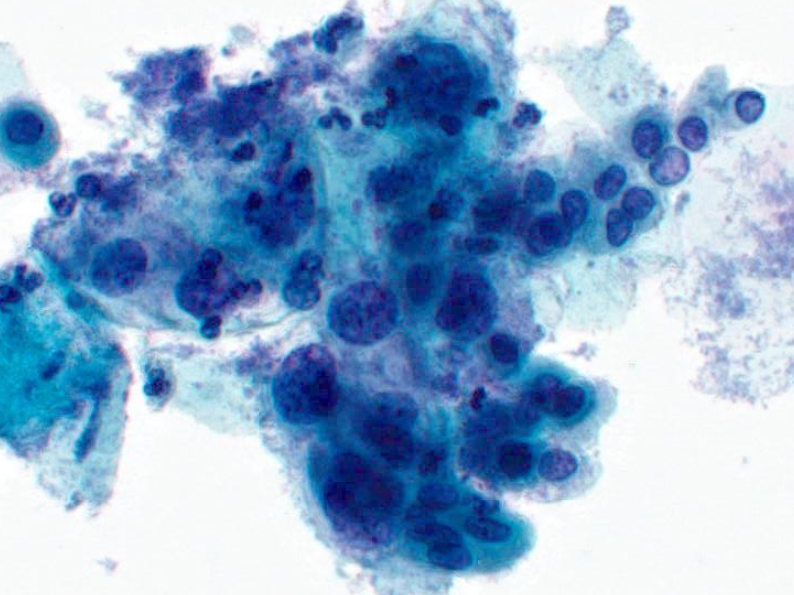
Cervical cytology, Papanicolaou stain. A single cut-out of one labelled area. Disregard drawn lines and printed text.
{"finding": "HSIL", "category": "epithelial cell abnormality, squamous"}